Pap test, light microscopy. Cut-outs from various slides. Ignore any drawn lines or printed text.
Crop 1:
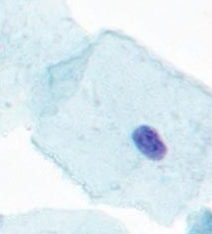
Seen here: intermediate squamous cell(s) (category: normal cellular component).
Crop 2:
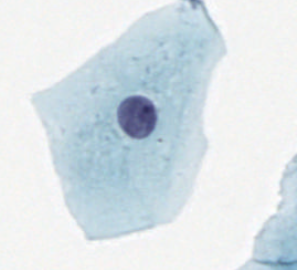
Read as intermediate squamous cell(s).
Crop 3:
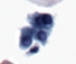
The finding here is endocervical glandular cell(s).